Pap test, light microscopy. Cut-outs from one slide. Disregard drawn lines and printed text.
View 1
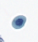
Finding: parabasal cell(s)
Category: normal cellular component
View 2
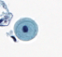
Finding: parabasal cell(s)
Category: normal cellular component
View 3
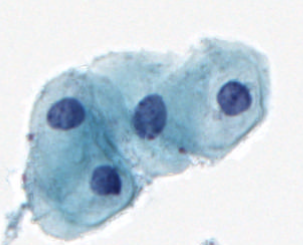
Finding: parabasal cell(s)
Category: normal cellular component
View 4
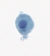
Finding: parabasal cell(s)
Category: normal cellular component